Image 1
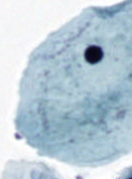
Pap test, light microscopy.
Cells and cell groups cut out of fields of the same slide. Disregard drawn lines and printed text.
{"finding": "superficial squamous cell(s)", "category": "normal cellular component"}
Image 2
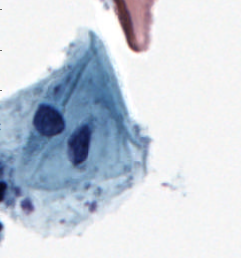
{"finding": "intermediate squamous cell(s)", "category": "normal cellular component"}